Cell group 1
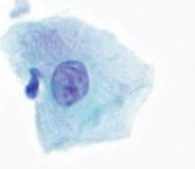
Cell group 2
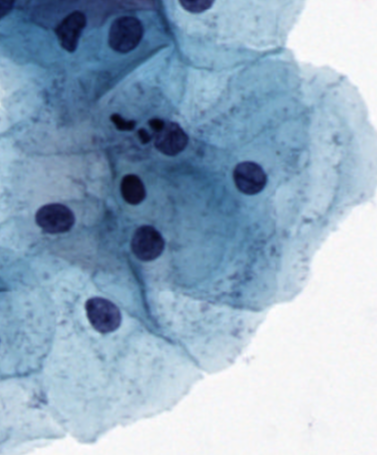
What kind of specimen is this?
Papanicolaou-stained cervical cytology.
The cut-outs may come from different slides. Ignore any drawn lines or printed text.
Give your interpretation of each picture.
Cell group 1: ASC-US
Cell group 2: intermediate squamous cell(s)